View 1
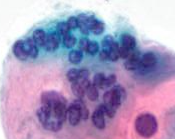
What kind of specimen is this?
Papanicolaou-stained cervical cytology.
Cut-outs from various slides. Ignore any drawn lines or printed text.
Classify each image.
Read as polymorphonuclear neutrophil(s).
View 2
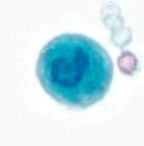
Interpretation: squamous metaplasia.
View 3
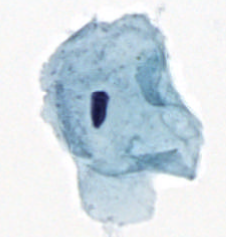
The finding here is superficial squamous cell(s).